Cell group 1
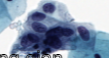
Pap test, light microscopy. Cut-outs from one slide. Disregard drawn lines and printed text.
Finding: ASC-H
Category: epithelial cell abnormality, squamous
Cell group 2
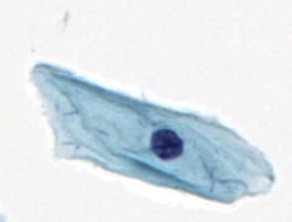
Finding: intermediate squamous cell(s)
Category: normal cellular component
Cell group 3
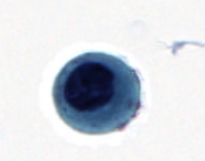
Finding: squamous metaplasia
Category: non-neoplastic finding
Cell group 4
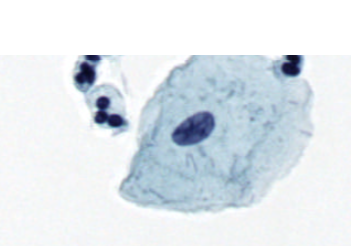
Finding: intermediate squamous cell(s)
Category: normal cellular component